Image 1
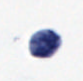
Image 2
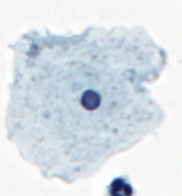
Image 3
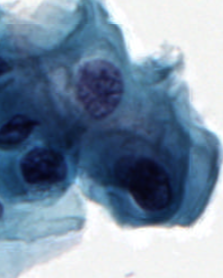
Cervical Pap test under the microscope.
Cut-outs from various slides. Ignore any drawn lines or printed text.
Image 1: lymphocyte(s)
Image 2: intermediate squamous cell(s)
Image 3: low-grade squamous intraepithelial lesion (LSIL)